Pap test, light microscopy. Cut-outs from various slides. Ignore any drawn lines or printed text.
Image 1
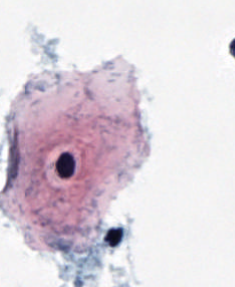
Squamous cell(s) with a perinuclear halo.
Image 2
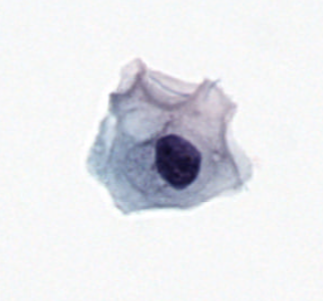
This shows atypical squamous cells of undetermined significance (ASC-US).
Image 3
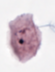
The finding here is superficial squamous cell(s).
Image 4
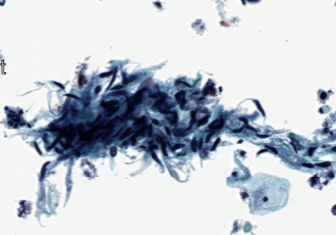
Read as squamous cell carcinoma (SCC).